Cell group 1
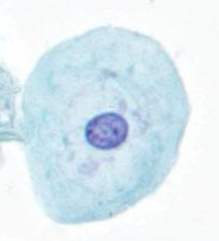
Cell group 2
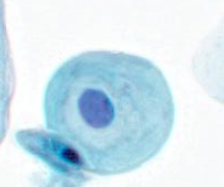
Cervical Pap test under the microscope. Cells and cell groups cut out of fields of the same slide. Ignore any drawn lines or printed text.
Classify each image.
Cell group 1: intermediate squamous cell(s)
Cell group 2: intermediate squamous cell(s)